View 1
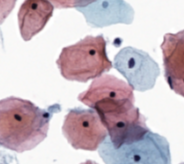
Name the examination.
Pap test, light microscopy.
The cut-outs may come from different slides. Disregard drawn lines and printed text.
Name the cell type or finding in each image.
This shows superficial squamous cell(s).
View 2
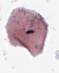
Superficial squamous cell(s).
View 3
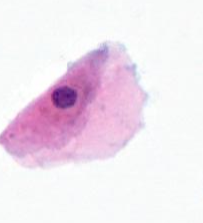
Seen here: superficial squamous cell(s) (category: normal cellular component).
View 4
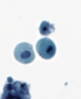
This shows squamous metaplasia.
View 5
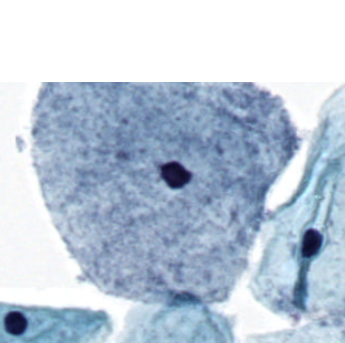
Read as shift in flora suggestive of bacterial vaginosis.
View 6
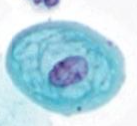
Read as squamous metaplasia.